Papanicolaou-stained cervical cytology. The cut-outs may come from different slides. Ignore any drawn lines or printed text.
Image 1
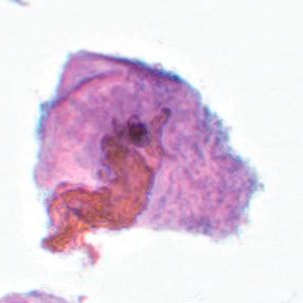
Finding: shift in flora suggestive of bacterial vaginosis
Category: organism
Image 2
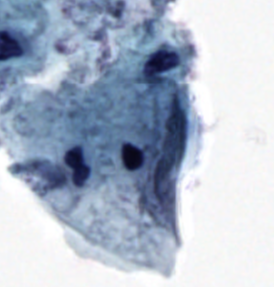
Finding: shift in flora suggestive of bacterial vaginosis
Category: organism
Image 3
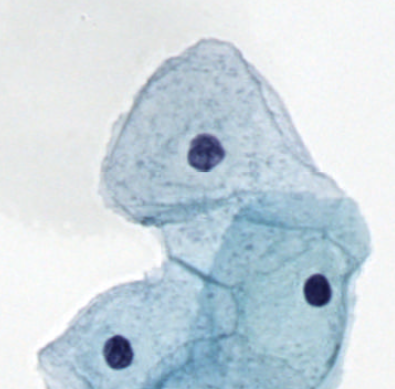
Finding: intermediate squamous cell(s)
Category: normal cellular component
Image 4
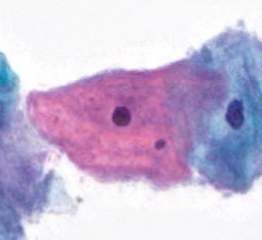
Finding: shift in flora suggestive of bacterial vaginosis
Category: organism
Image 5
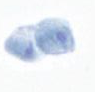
Finding: Trichomonas vaginalis
Category: organism
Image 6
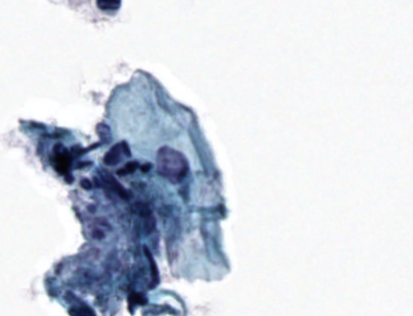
Finding: ASC-US
Category: epithelial cell abnormality, squamous